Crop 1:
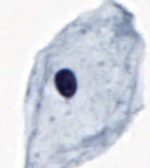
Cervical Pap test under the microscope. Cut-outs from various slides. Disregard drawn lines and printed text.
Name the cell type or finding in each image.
Superficial squamous cell(s).
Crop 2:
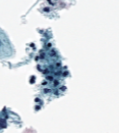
Polymorphonuclear neutrophil(s).
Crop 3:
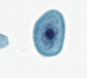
Interpretation: squamous metaplasia.
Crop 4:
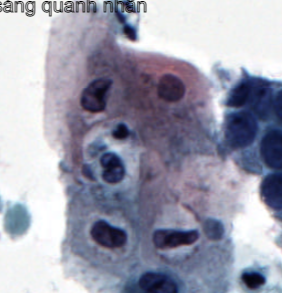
This shows low-grade squamous intraepithelial lesion (LSIL).
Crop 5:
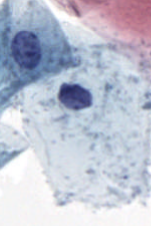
Intermediate squamous cell(s).